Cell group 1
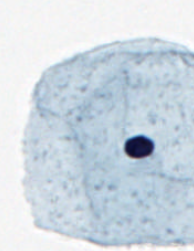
Gynecologic cytology (Pap test).
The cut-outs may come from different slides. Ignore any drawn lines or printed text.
Finding: superficial squamous cell(s)
Category: normal cellular component
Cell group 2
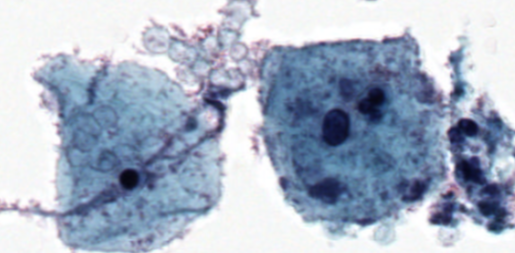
Finding: intermediate squamous cell(s)
Category: normal cellular component
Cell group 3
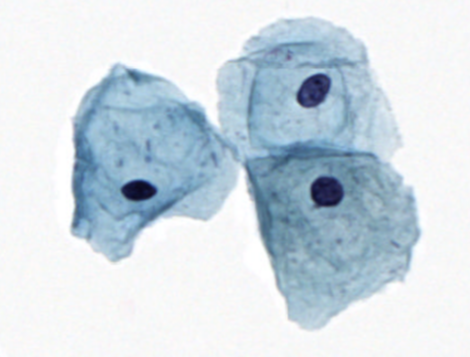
Finding: intermediate squamous cell(s)
Category: normal cellular component
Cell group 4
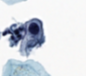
Finding: LSIL
Category: epithelial cell abnormality, squamous